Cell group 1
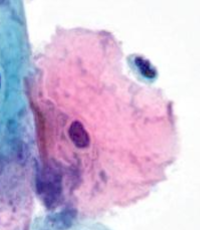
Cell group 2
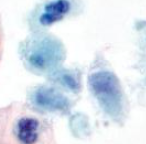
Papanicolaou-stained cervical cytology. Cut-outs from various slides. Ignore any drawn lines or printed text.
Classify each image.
Cell group 1: superficial squamous cell(s)
Cell group 2: Trichomonas vaginalis